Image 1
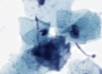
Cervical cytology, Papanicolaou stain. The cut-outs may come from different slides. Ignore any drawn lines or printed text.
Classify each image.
Seen here: Candida spp. (category: organism).
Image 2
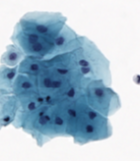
The finding here is intermediate squamous cell(s).
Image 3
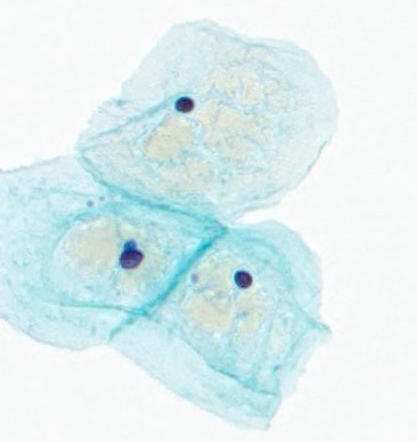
Read as superficial squamous cell(s).
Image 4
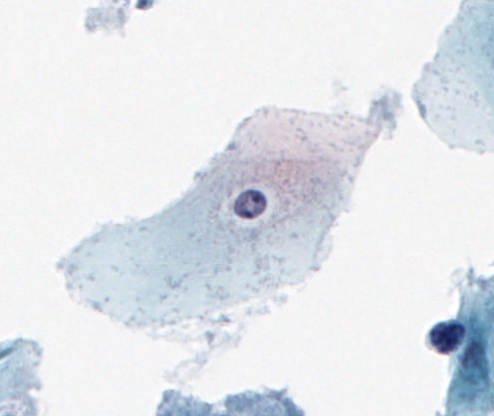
Squamous cell(s) with a perinuclear halo.
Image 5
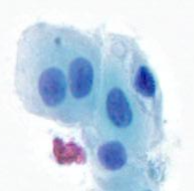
Interpretation: squamous metaplasia.
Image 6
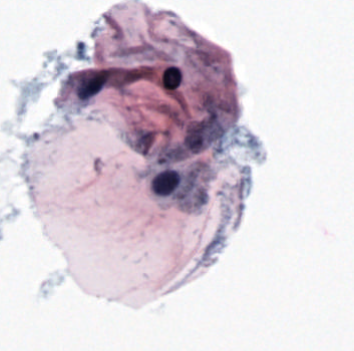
Interpretation: superficial squamous cell(s).
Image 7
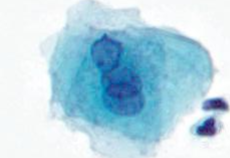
Read as intermediate squamous cell(s).
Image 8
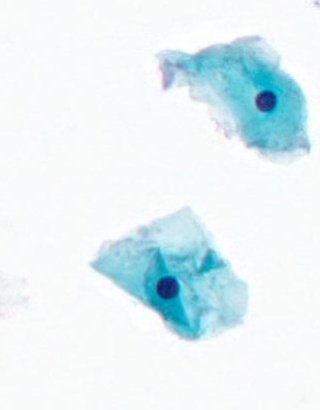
The finding here is intermediate squamous cell(s).